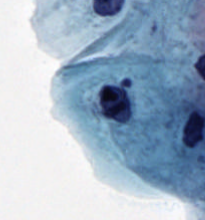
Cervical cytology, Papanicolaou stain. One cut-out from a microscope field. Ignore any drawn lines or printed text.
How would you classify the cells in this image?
This shows intermediate squamous cell(s).